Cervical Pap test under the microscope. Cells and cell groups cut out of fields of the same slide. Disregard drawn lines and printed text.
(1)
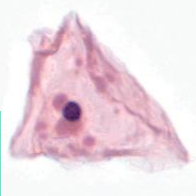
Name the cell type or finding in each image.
Seen here: superficial squamous cell(s) (category: normal cellular component).
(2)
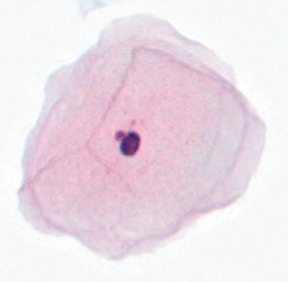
Superficial squamous cell(s). Category: normal cellular component.
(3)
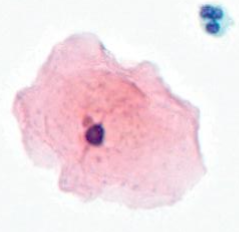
Interpretation: superficial squamous cell(s).
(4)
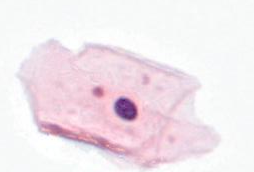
Superficial squamous cell(s). Category: normal cellular component.
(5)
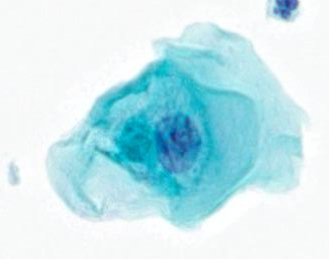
Read as low-grade squamous intraepithelial lesion (LSIL).
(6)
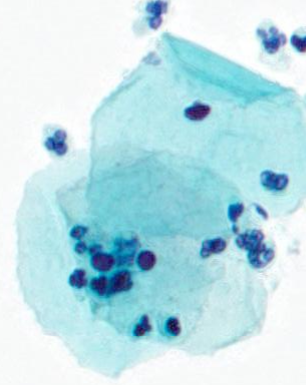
Superficial squamous cell(s). Category: normal cellular component.